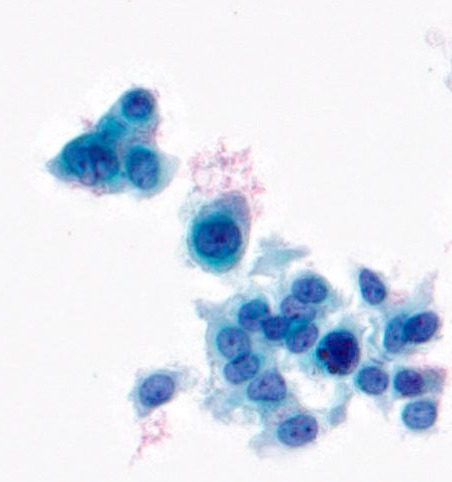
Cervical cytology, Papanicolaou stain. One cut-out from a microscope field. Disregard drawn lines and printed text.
{"finding": "HSIL", "category": "epithelial cell abnormality, squamous"}